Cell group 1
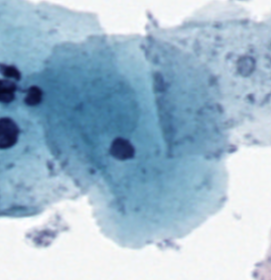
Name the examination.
Gynecologic cytology (Pap test).
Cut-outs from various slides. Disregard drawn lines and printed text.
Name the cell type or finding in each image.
Read as superficial squamous cell(s).
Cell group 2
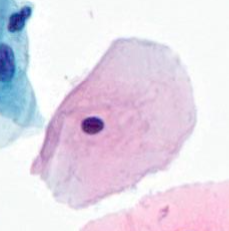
Read as superficial squamous cell(s).
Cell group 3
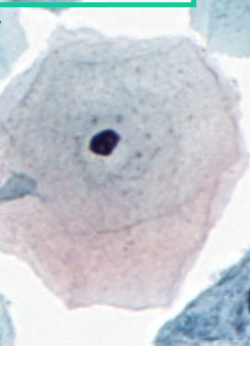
Interpretation: superficial squamous cell(s).
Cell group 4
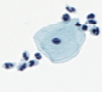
Intermediate squamous cell(s).
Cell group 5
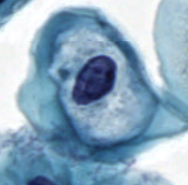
The finding here is LSIL.
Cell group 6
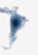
Squamous metaplasia.